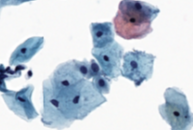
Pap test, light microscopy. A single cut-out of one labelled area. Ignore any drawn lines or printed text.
Seen here: intermediate squamous cell(s) (category: normal cellular component).